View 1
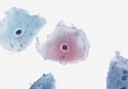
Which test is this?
Papanicolaou-stained cervical cytology.
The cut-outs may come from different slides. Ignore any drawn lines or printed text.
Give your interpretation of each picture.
Squamous cell(s) with a perinuclear halo.
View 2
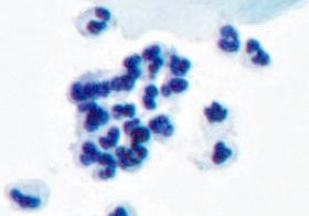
The finding here is polymorphonuclear neutrophil(s).
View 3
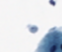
Interpretation: Trichomonas vaginalis.
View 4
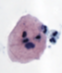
Superficial squamous cell(s).
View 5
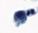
The finding here is atypical squamous cells, cannot exclude HSIL (ASC-H).
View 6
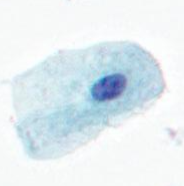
Read as intermediate squamous cell(s).
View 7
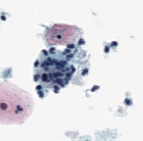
Polymorphonuclear neutrophil(s).
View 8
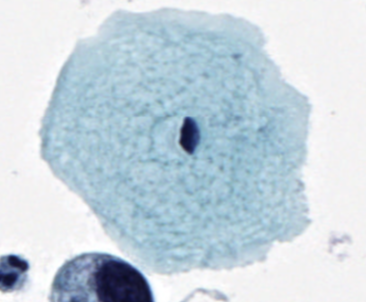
The finding here is superficial squamous cell(s).